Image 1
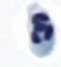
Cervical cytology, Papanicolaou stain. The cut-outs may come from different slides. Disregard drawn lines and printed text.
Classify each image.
Interpretation: polymorphonuclear neutrophil(s).
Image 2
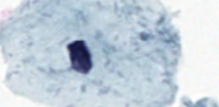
Interpretation: intermediate squamous cell(s).
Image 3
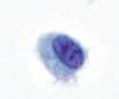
Histiocyte(s).
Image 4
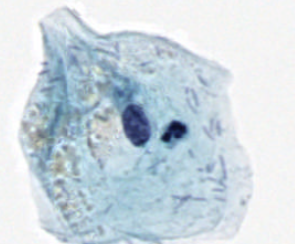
Intermediate squamous cell(s). Category: normal cellular component.